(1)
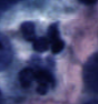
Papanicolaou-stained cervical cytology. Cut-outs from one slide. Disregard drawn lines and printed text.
This shows polymorphonuclear neutrophil(s).
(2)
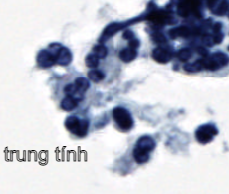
Interpretation: polymorphonuclear neutrophil(s).
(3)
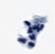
This shows polymorphonuclear neutrophil(s).
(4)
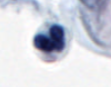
Interpretation: polymorphonuclear neutrophil(s).
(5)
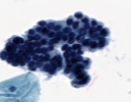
Read as endocervical glandular cell(s).
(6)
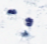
Read as polymorphonuclear neutrophil(s).
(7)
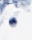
Interpretation: polymorphonuclear neutrophil(s).
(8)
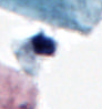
Polymorphonuclear neutrophil(s).